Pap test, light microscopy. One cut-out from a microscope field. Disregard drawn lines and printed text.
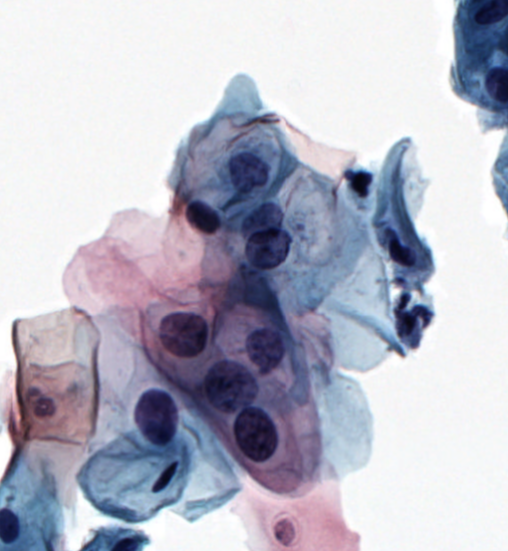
This shows LSIL.